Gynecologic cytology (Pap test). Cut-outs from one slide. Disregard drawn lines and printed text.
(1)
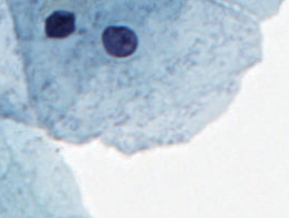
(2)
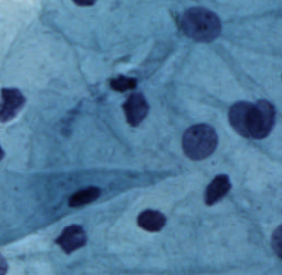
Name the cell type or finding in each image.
Image 1: intermediate squamous cell(s)
Image 2: intermediate squamous cell(s)